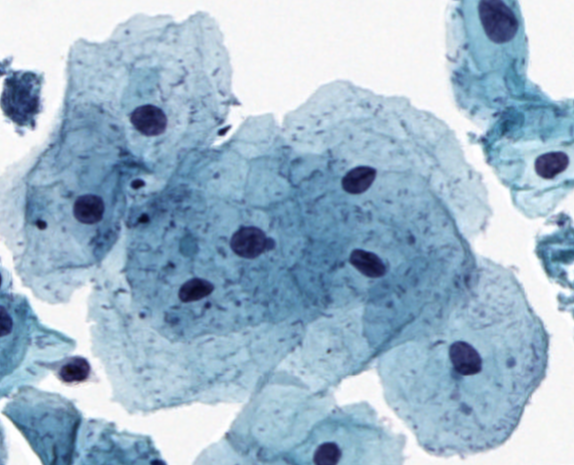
Papanicolaou-stained cervical cytology.
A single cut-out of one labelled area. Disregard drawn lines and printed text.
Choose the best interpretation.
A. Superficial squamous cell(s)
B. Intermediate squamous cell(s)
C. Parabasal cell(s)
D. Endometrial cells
B. Intermediate squamous cell(s)